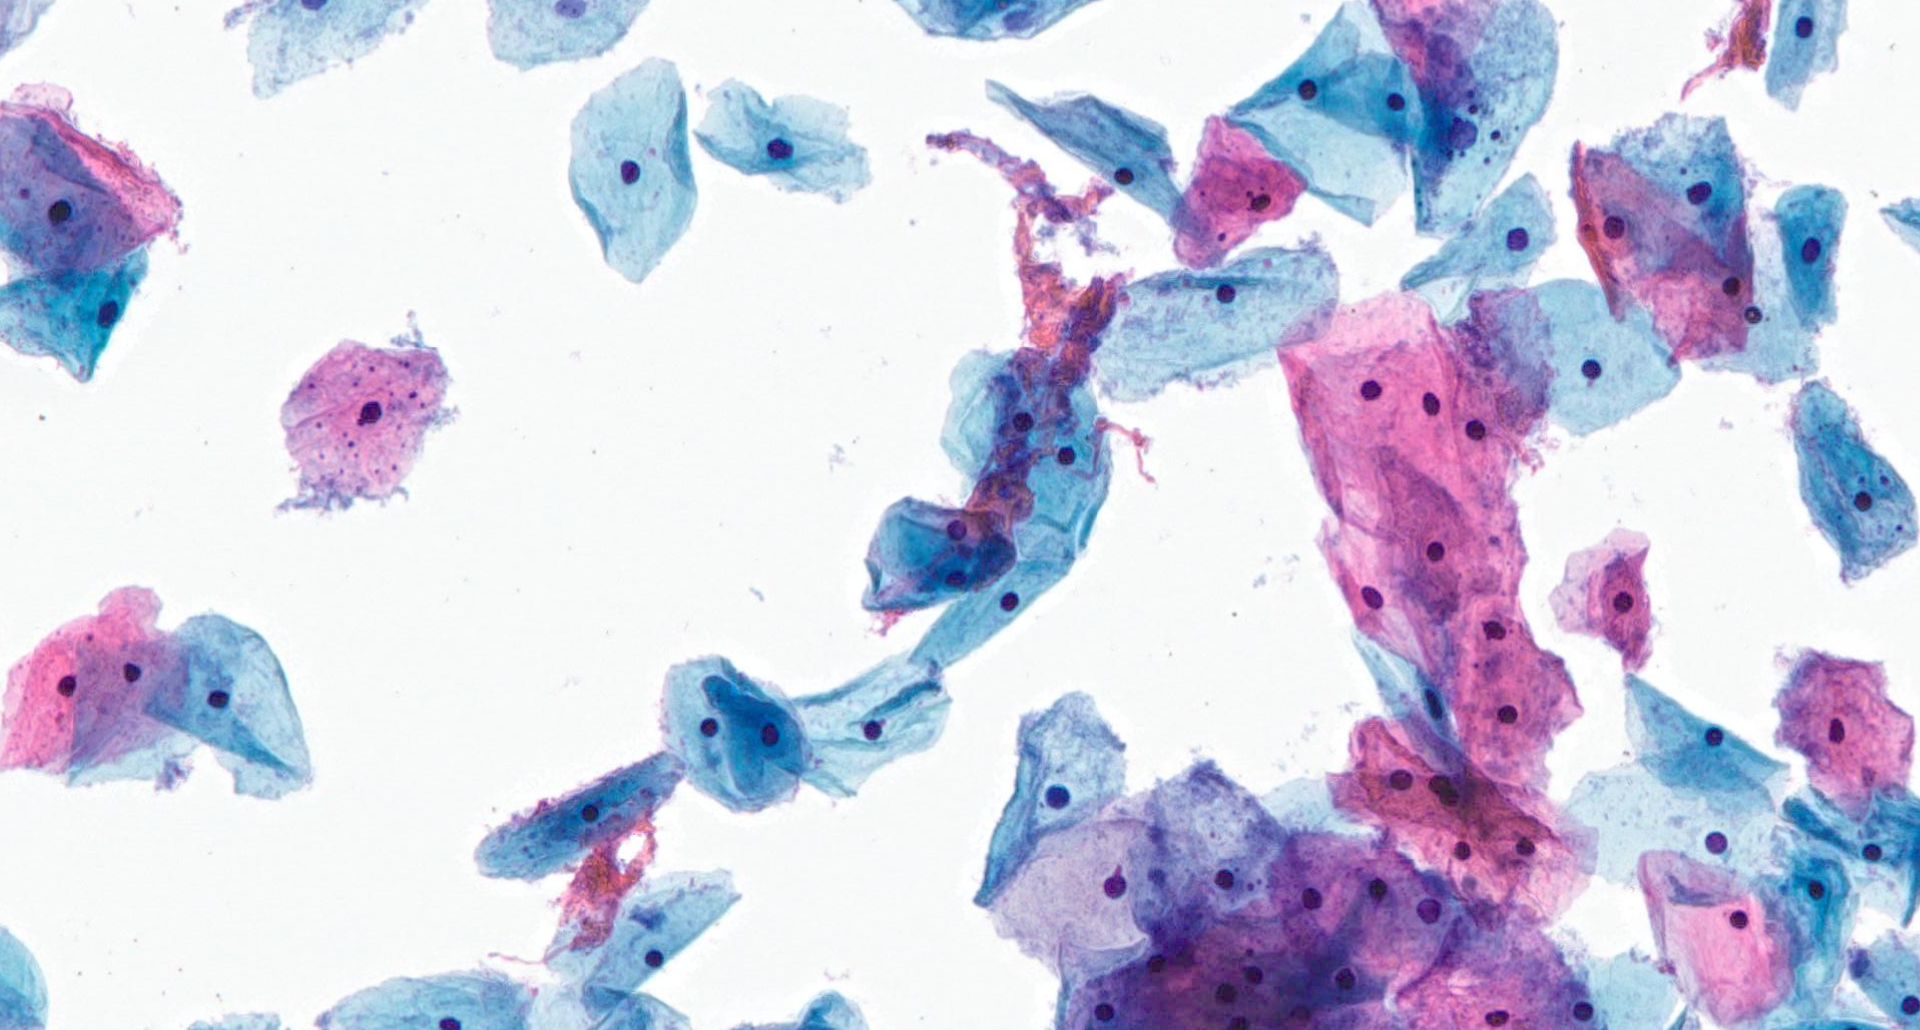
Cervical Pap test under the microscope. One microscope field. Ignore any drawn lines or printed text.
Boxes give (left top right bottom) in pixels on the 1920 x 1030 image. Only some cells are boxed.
Superficial squamous cell(s) at (140 580 357 840)
Superficial squamous cell(s) at (218 300 493 538)
Superficial squamous cell(s) at (523 16 727 314)
Superficial squamous cell(s) at (687 47 896 238)
Gardnerella vaginalis at (961 673 1141 908)
Superficial squamous cell(s) at (1776 368 1920 598)